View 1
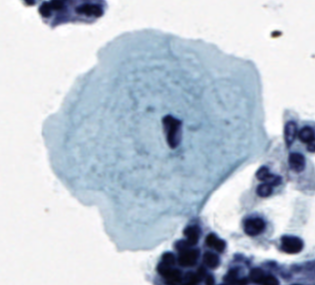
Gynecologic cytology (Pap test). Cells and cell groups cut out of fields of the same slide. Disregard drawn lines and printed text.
Finding: superficial squamous cell(s)
Category: normal cellular component
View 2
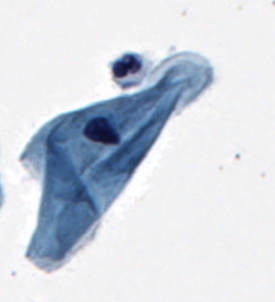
Finding: intermediate squamous cell(s)
Category: normal cellular component
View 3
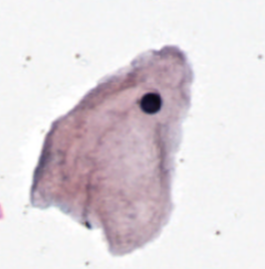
Finding: superficial squamous cell(s)
Category: normal cellular component
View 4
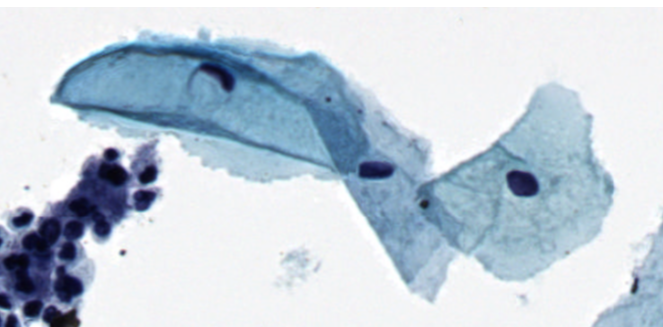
Finding: superficial squamous cell(s)
Category: normal cellular component
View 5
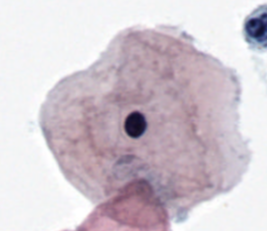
Finding: superficial squamous cell(s)
Category: normal cellular component